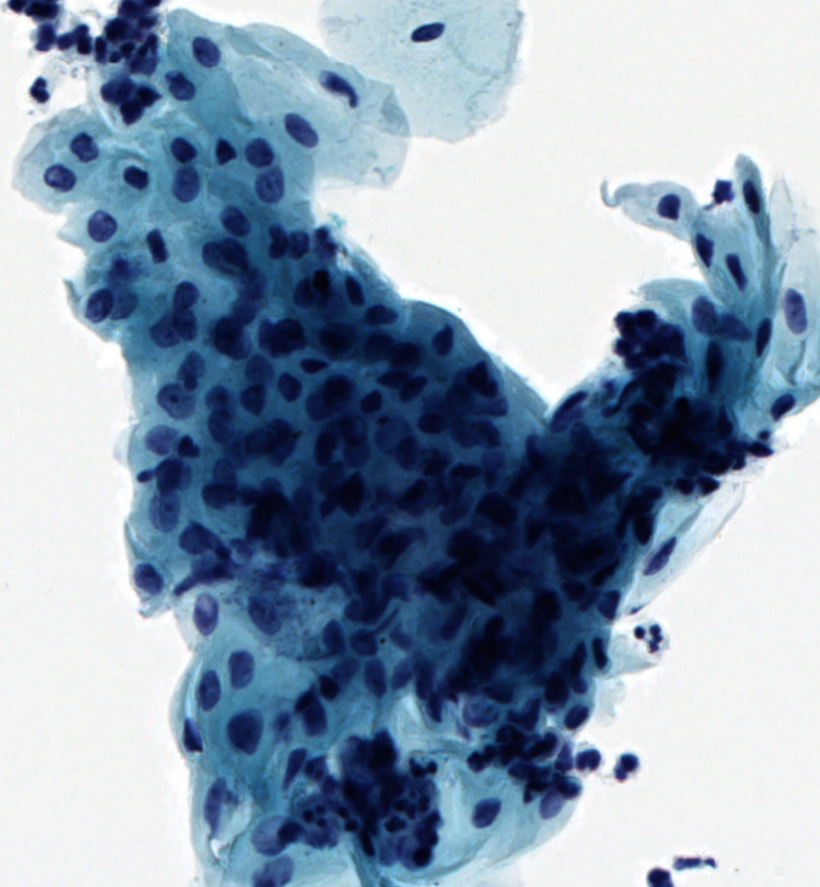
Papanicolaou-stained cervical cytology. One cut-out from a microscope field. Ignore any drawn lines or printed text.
Squamous cell(s) with repair. Category: non-neoplastic finding.